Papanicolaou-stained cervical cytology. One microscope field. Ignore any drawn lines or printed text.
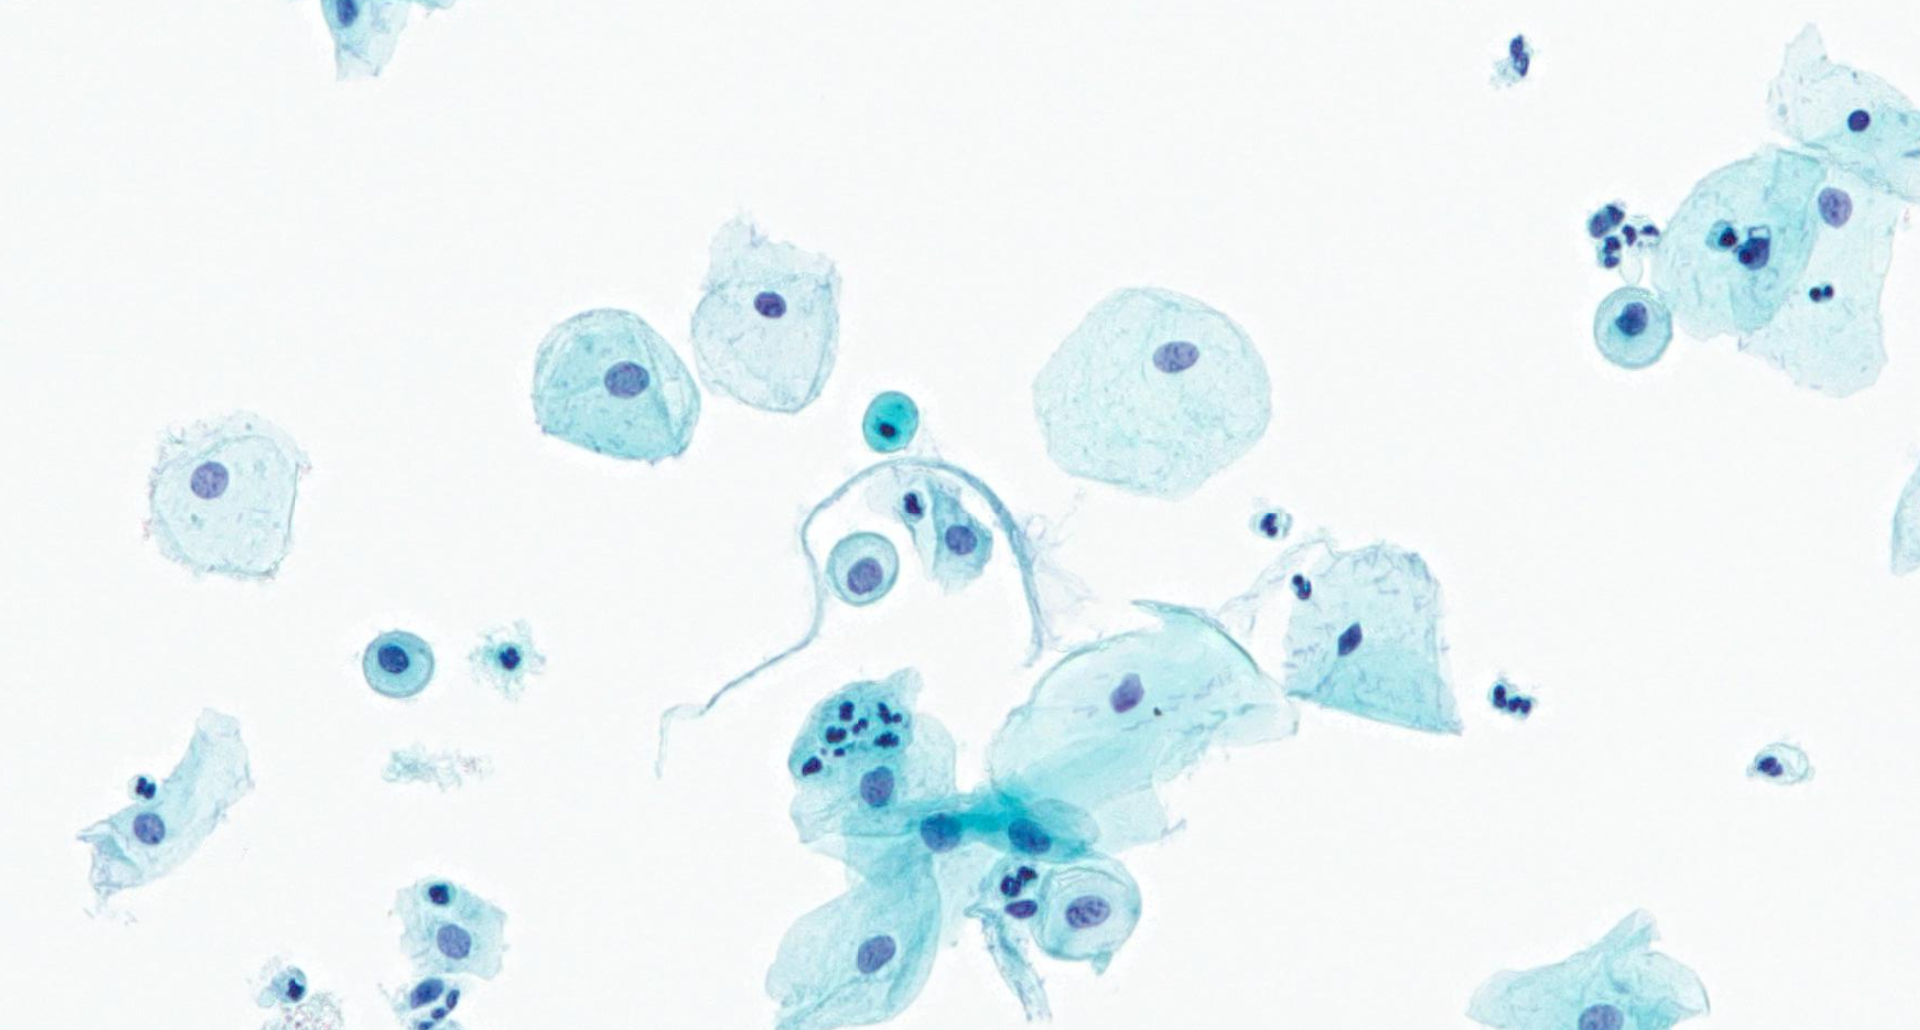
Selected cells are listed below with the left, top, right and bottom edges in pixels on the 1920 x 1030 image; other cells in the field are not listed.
- left=328, top=611, right=464, bottom=726: squamous metaplasia
- left=797, top=504, right=938, bottom=644: squamous metaplasia